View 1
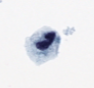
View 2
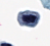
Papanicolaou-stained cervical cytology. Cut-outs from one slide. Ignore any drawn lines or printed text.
View 1: atypical squamous cells, cannot exclude HSIL (ASC-H)
View 2: atypical squamous cells, cannot exclude HSIL (ASC-H)